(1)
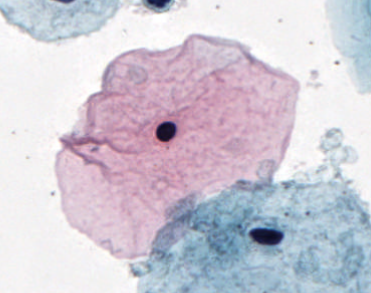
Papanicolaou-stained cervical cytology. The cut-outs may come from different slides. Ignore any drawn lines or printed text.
Finding: superficial squamous cell(s)
Category: normal cellular component
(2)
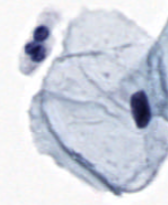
Finding: intermediate squamous cell(s)
Category: normal cellular component
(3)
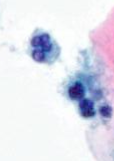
Finding: polymorphonuclear neutrophil(s)